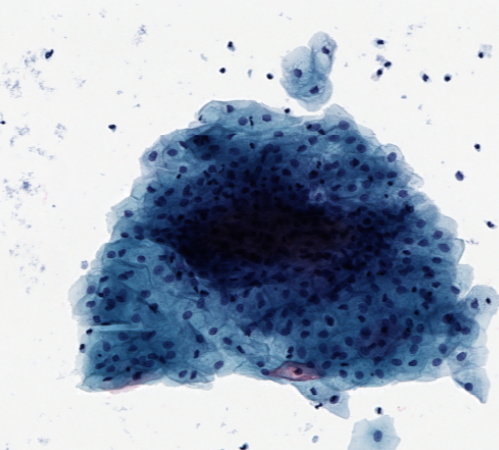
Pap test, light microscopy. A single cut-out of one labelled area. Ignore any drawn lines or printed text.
Atypical squamous cells of undetermined significance (ASC-US).